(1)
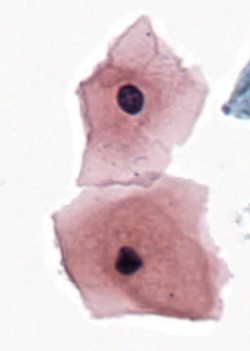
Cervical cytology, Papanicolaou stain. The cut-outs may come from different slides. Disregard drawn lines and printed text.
Superficial squamous cell(s). Category: normal cellular component.
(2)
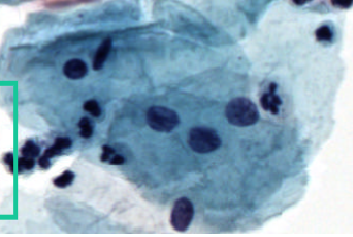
Interpretation: intermediate squamous cell(s).
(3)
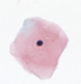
Superficial squamous cell(s).
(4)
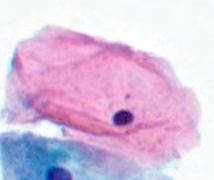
This shows superficial squamous cell(s).